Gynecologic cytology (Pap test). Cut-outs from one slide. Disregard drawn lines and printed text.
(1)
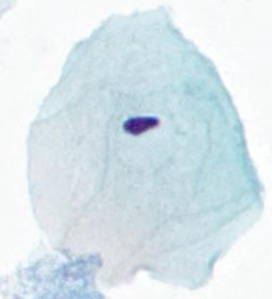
Finding: superficial squamous cell(s)
Category: normal cellular component
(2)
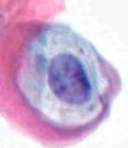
Finding: low-grade squamous intraepithelial lesion (LSIL)
Category: epithelial cell abnormality, squamous
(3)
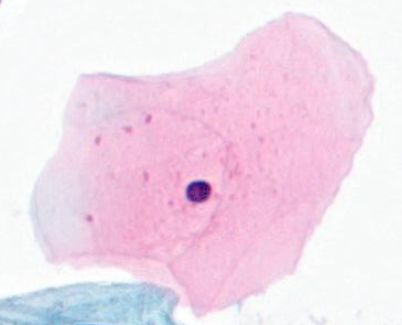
Finding: superficial squamous cell(s)
Category: normal cellular component